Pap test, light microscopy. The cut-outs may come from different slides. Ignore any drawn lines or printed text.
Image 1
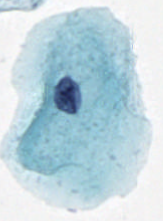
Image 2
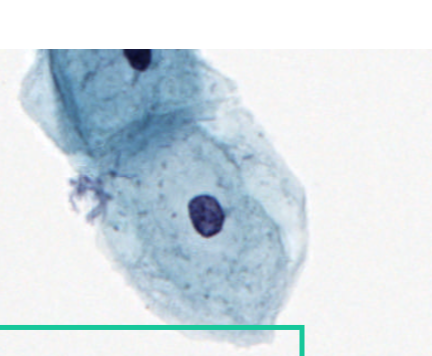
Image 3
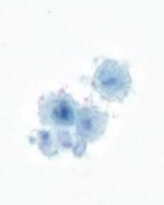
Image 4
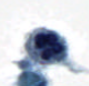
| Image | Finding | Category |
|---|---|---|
| 1 | intermediate squamous cell(s) | normal cellular component |
| 2 | intermediate squamous cell(s) | normal cellular component |
| 3 | Trichomonas vaginalis | organism |
| 4 | polymorphonuclear neutrophil(s) | - |